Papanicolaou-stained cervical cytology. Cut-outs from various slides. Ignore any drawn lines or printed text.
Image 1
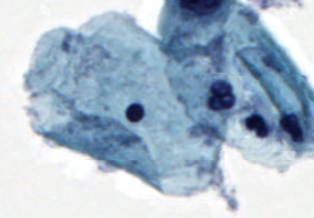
Finding: superficial squamous cell(s)
Category: normal cellular component
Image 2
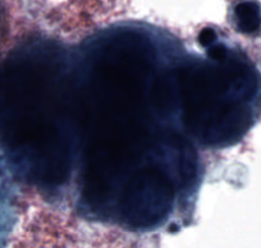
Finding: cellular changes consistent with herpes simplex virus
Category: organism
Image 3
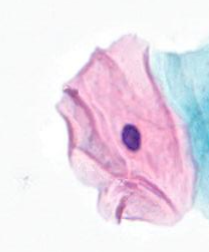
Finding: superficial squamous cell(s)
Category: normal cellular component
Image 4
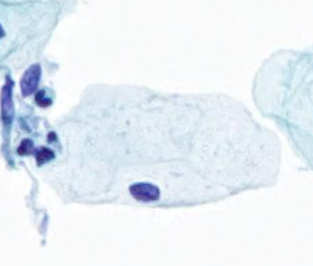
Finding: superficial squamous cell(s)
Category: normal cellular component
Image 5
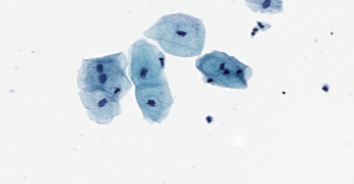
Finding: intermediate squamous cell(s)
Category: normal cellular component
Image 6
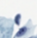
Finding: Trichomonas vaginalis
Category: organism